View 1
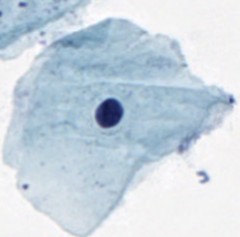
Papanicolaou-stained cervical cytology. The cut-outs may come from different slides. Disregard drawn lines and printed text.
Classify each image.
This shows intermediate squamous cell(s).
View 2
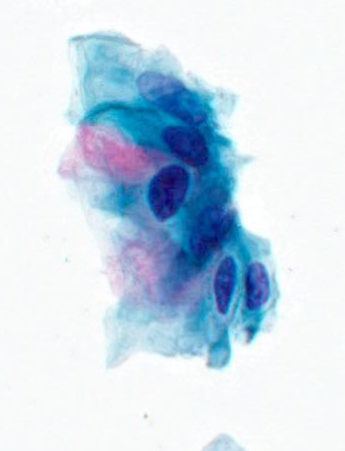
Seen here: ASC-US (category: epithelial cell abnormality, squamous).
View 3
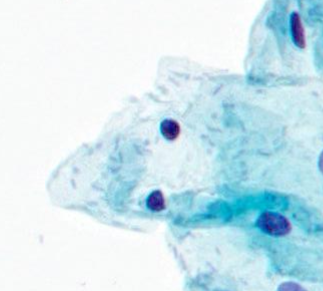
Interpretation: superficial squamous cell(s).
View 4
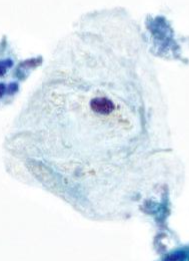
The finding here is superficial squamous cell(s).
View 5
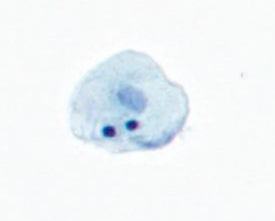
The finding here is superficial squamous cell(s).
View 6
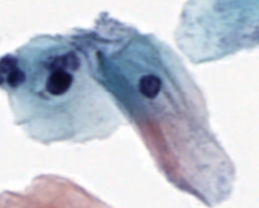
Superficial squamous cell(s).
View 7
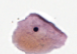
Seen here: superficial squamous cell(s) (category: normal cellular component).
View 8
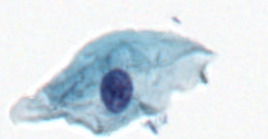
The finding here is ASC-US.